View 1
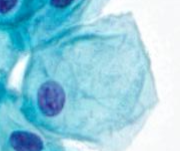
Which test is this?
Pap test, light microscopy.
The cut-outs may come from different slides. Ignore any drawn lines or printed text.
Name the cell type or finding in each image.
This shows intermediate squamous cell(s).
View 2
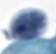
Read as Trichomonas vaginalis.
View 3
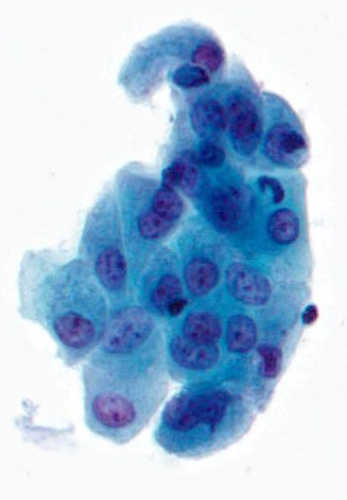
Squamous cell(s) with repair.
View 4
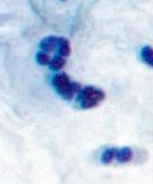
This shows polymorphonuclear neutrophil(s).
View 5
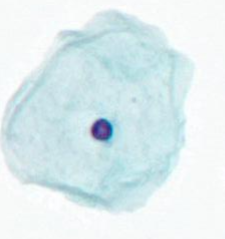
Seen here: superficial squamous cell(s) (category: normal cellular component).